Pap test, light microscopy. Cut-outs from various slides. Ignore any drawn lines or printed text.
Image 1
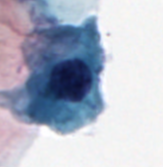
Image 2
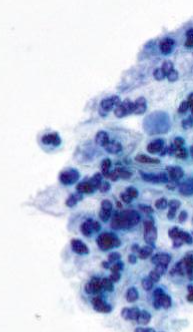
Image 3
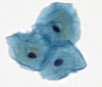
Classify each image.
Image 1: squamous metaplasia
Image 2: neutrophil(s)
Image 3: superficial squamous cell(s)